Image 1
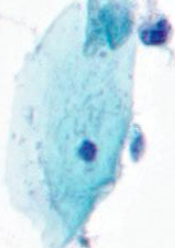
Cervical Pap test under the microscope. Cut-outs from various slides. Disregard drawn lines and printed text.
Finding: superficial squamous cell(s)
Category: normal cellular component
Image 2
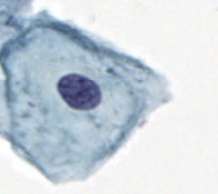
Finding: intermediate squamous cell(s)
Category: normal cellular component
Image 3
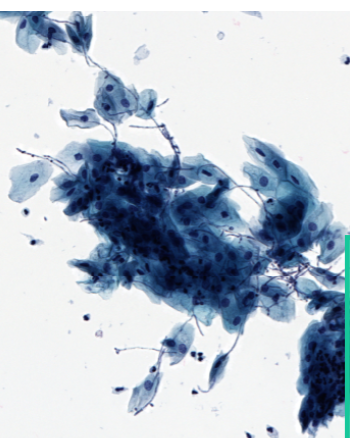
Finding: fungal organisms morphologically consistent with Candida spp.
Category: organism